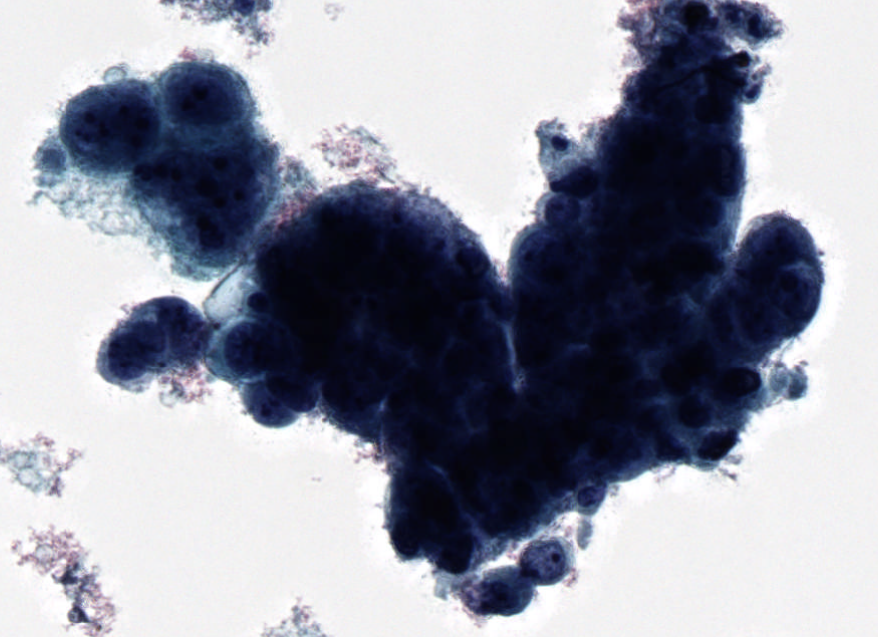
Gynecologic cytology (Pap test).
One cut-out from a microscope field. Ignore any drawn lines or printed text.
Finding: adenocarcinoma, NOS
Category: epithelial cell abnormality, glandular